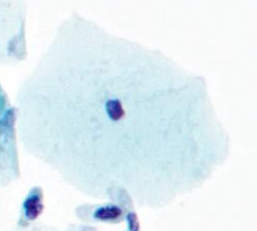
Cervical Pap test under the microscope.
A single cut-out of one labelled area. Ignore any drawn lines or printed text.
Read as intermediate squamous cell(s).